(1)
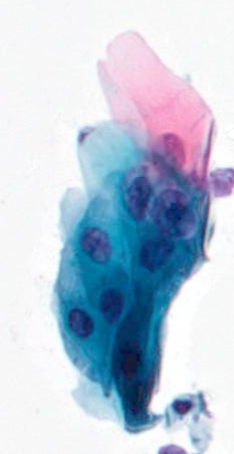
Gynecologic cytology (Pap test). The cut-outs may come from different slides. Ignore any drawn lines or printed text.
This shows atypical squamous cells of undetermined significance (ASC-US).
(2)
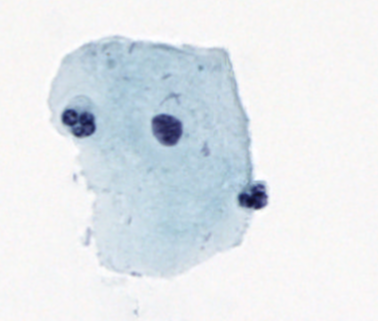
The finding here is intermediate squamous cell(s).
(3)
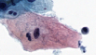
Superficial squamous cell(s). Category: normal cellular component.
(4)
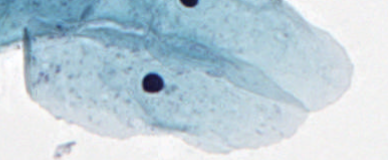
Superficial squamous cell(s).